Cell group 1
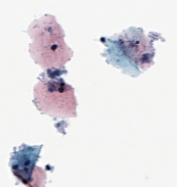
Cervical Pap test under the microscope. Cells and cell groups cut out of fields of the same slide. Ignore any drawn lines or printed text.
Seen here: Gardnerella vaginalis (shift in flora suggestive of bacterial vaginosis) (category: organism).
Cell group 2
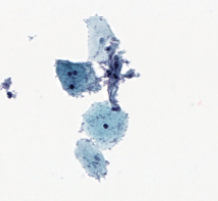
Seen here: Gardnerella vaginalis (shift in flora suggestive of bacterial vaginosis) (category: organism).